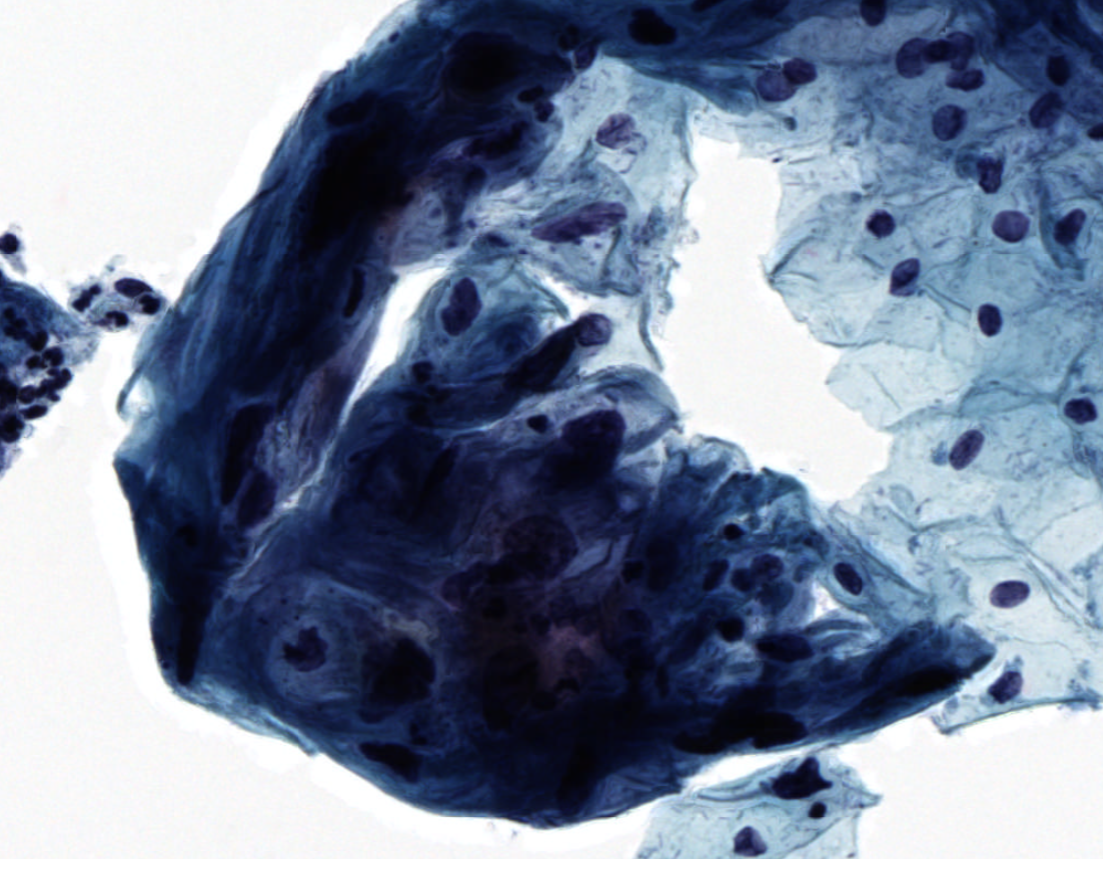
Gynecologic cytology (Pap test).
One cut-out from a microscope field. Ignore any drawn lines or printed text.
Finding: ASC-US
Category: epithelial cell abnormality, squamous